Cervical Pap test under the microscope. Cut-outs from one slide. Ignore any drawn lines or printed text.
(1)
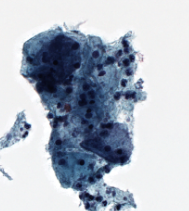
This shows Gardnerella vaginalis (shift in flora suggestive of bacterial vaginosis).
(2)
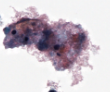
Read as Gardnerella vaginalis (shift in flora suggestive of bacterial vaginosis).
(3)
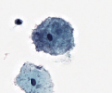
Read as Gardnerella vaginalis (shift in flora suggestive of bacterial vaginosis).
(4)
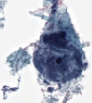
Gardnerella vaginalis (shift in flora suggestive of bacterial vaginosis).
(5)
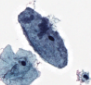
Read as Gardnerella vaginalis (shift in flora suggestive of bacterial vaginosis).
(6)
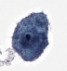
Interpretation: Gardnerella vaginalis (shift in flora suggestive of bacterial vaginosis).